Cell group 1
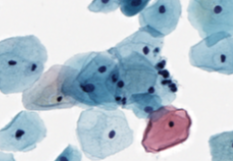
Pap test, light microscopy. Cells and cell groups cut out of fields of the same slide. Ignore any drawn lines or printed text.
{"finding": "intermediate squamous cell(s)", "category": "normal cellular component"}
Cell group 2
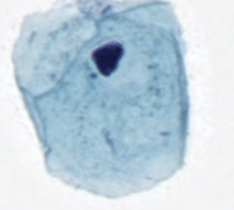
{"finding": "superficial squamous cell(s)", "category": "normal cellular component"}
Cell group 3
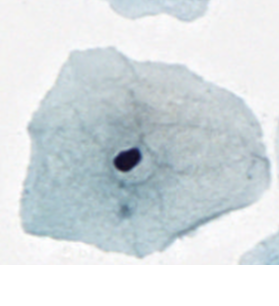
{"finding": "superficial squamous cell(s)", "category": "normal cellular component"}